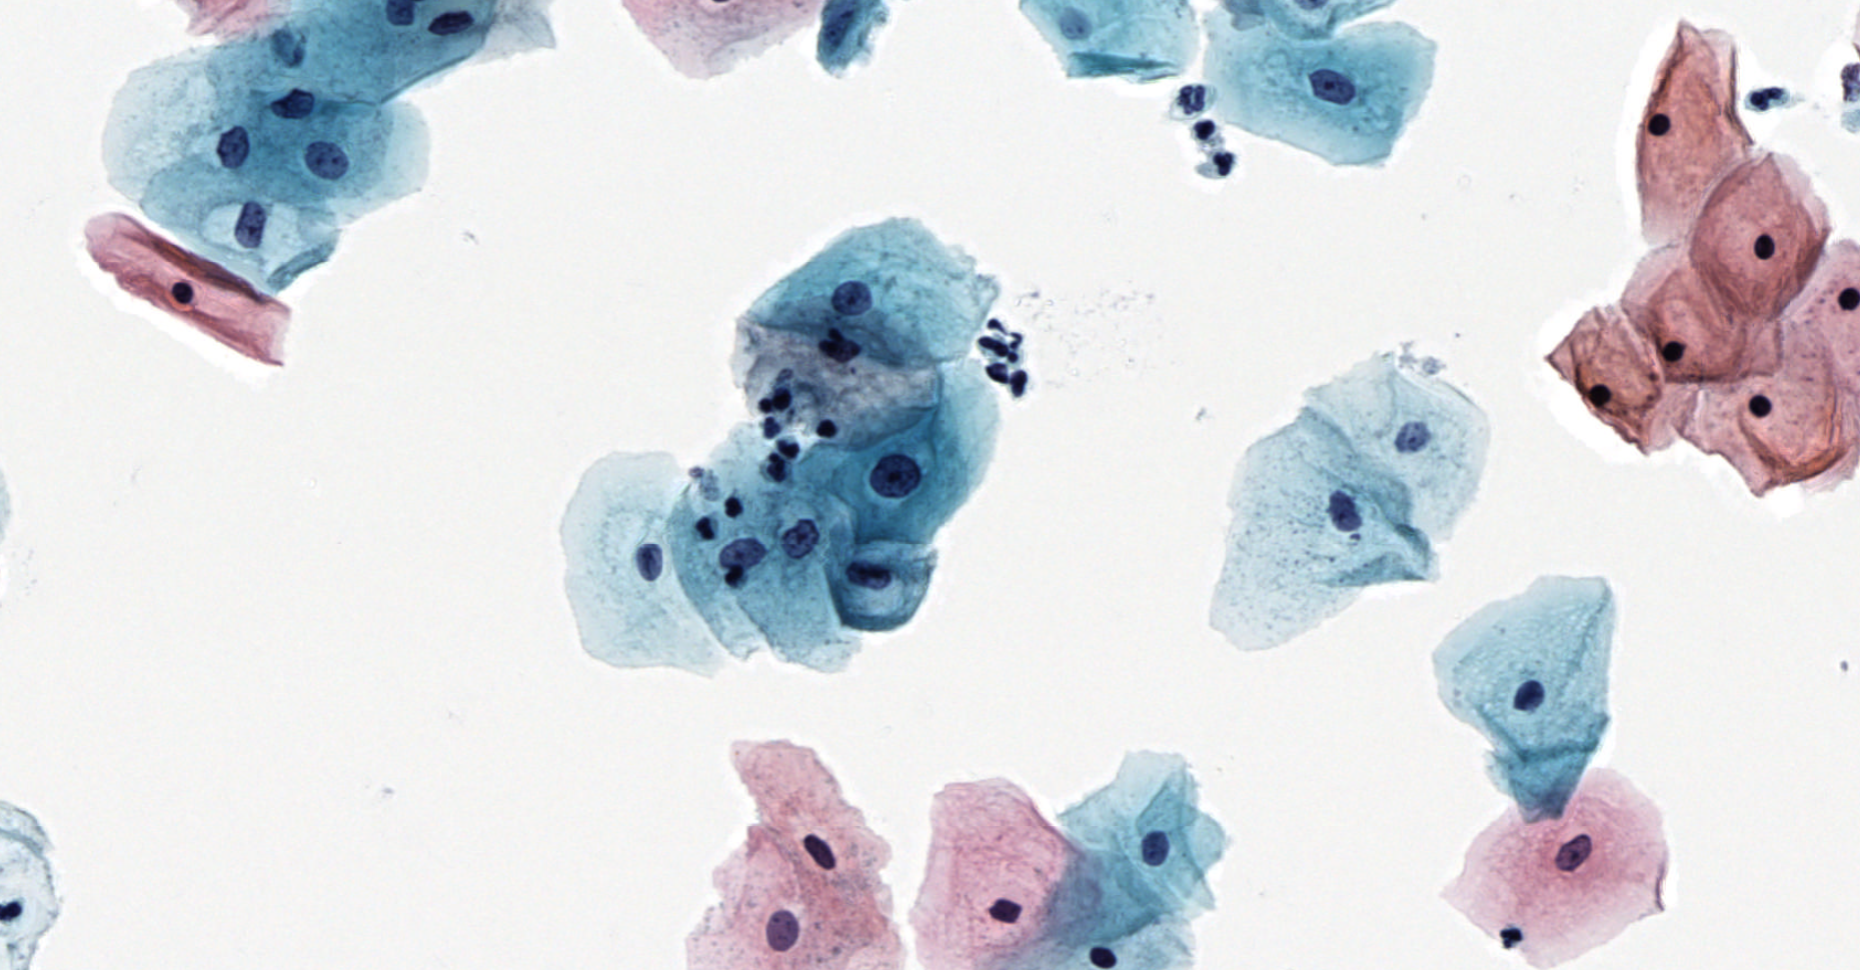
Cervical cytology, Papanicolaou stain.
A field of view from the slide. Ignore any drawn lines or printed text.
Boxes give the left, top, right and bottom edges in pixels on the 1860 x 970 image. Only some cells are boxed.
1. Intermediate squamous cell(s): left=559, top=233, right=1156, bottom=728